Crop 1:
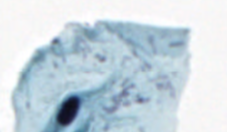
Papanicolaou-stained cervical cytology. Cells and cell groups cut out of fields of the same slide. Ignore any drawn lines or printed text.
Finding: superficial squamous cell(s)
Category: normal cellular component
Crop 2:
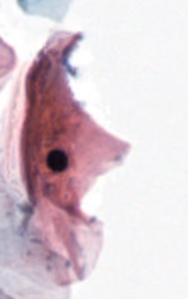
Finding: superficial squamous cell(s)
Category: normal cellular component
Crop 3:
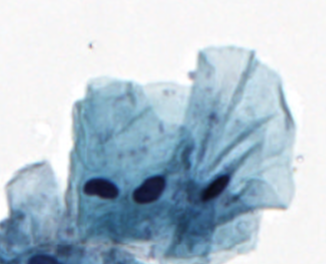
Finding: superficial squamous cell(s)
Category: normal cellular component